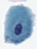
Cervical Pap test under the microscope.
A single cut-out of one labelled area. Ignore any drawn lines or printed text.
{"finding": "intermediate squamous cell(s)", "category": "normal cellular component"}